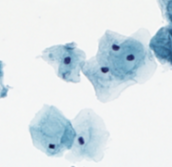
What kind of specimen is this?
Papanicolaou-stained cervical cytology.
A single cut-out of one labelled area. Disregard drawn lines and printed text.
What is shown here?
Seen here: superficial squamous cell(s) (category: normal cellular component).